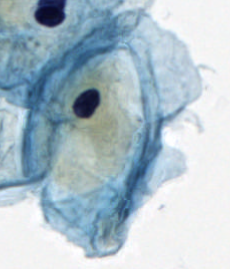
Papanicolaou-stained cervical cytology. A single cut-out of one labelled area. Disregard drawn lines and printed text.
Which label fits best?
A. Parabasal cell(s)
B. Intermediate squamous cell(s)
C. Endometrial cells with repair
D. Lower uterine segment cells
B. Intermediate squamous cell(s)